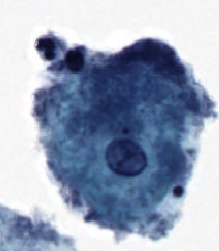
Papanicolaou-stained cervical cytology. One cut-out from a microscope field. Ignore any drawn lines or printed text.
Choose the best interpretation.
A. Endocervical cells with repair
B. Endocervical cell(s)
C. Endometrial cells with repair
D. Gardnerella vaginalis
D. Gardnerella vaginalis